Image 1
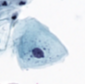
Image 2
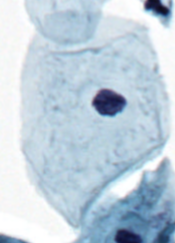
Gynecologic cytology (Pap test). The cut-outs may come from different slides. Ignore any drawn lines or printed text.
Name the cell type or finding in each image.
Image 1: intermediate squamous cell(s)
Image 2: intermediate squamous cell(s)